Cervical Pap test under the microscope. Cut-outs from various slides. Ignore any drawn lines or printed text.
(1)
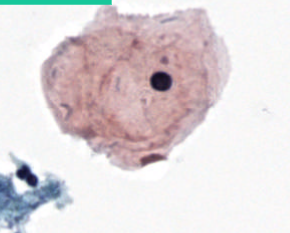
Interpretation: superficial squamous cell(s).
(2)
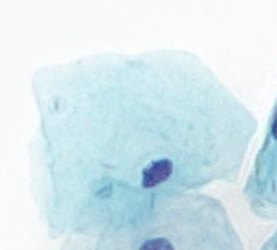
Interpretation: superficial squamous cell(s).
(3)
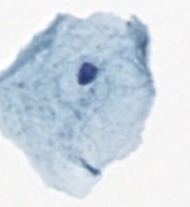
Seen here: intermediate squamous cell(s) (category: normal cellular component).